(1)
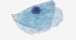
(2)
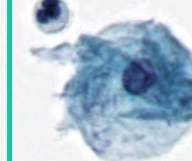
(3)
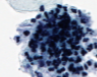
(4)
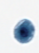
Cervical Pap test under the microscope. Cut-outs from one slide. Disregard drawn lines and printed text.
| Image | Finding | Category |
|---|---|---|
| 1 | intermediate squamous cell(s) | normal cellular component |
| 2 | intermediate squamous cell(s) | normal cellular component |
| 3 | neutrophil(s) | - |
| 4 | parabasal cell(s) | normal cellular component |